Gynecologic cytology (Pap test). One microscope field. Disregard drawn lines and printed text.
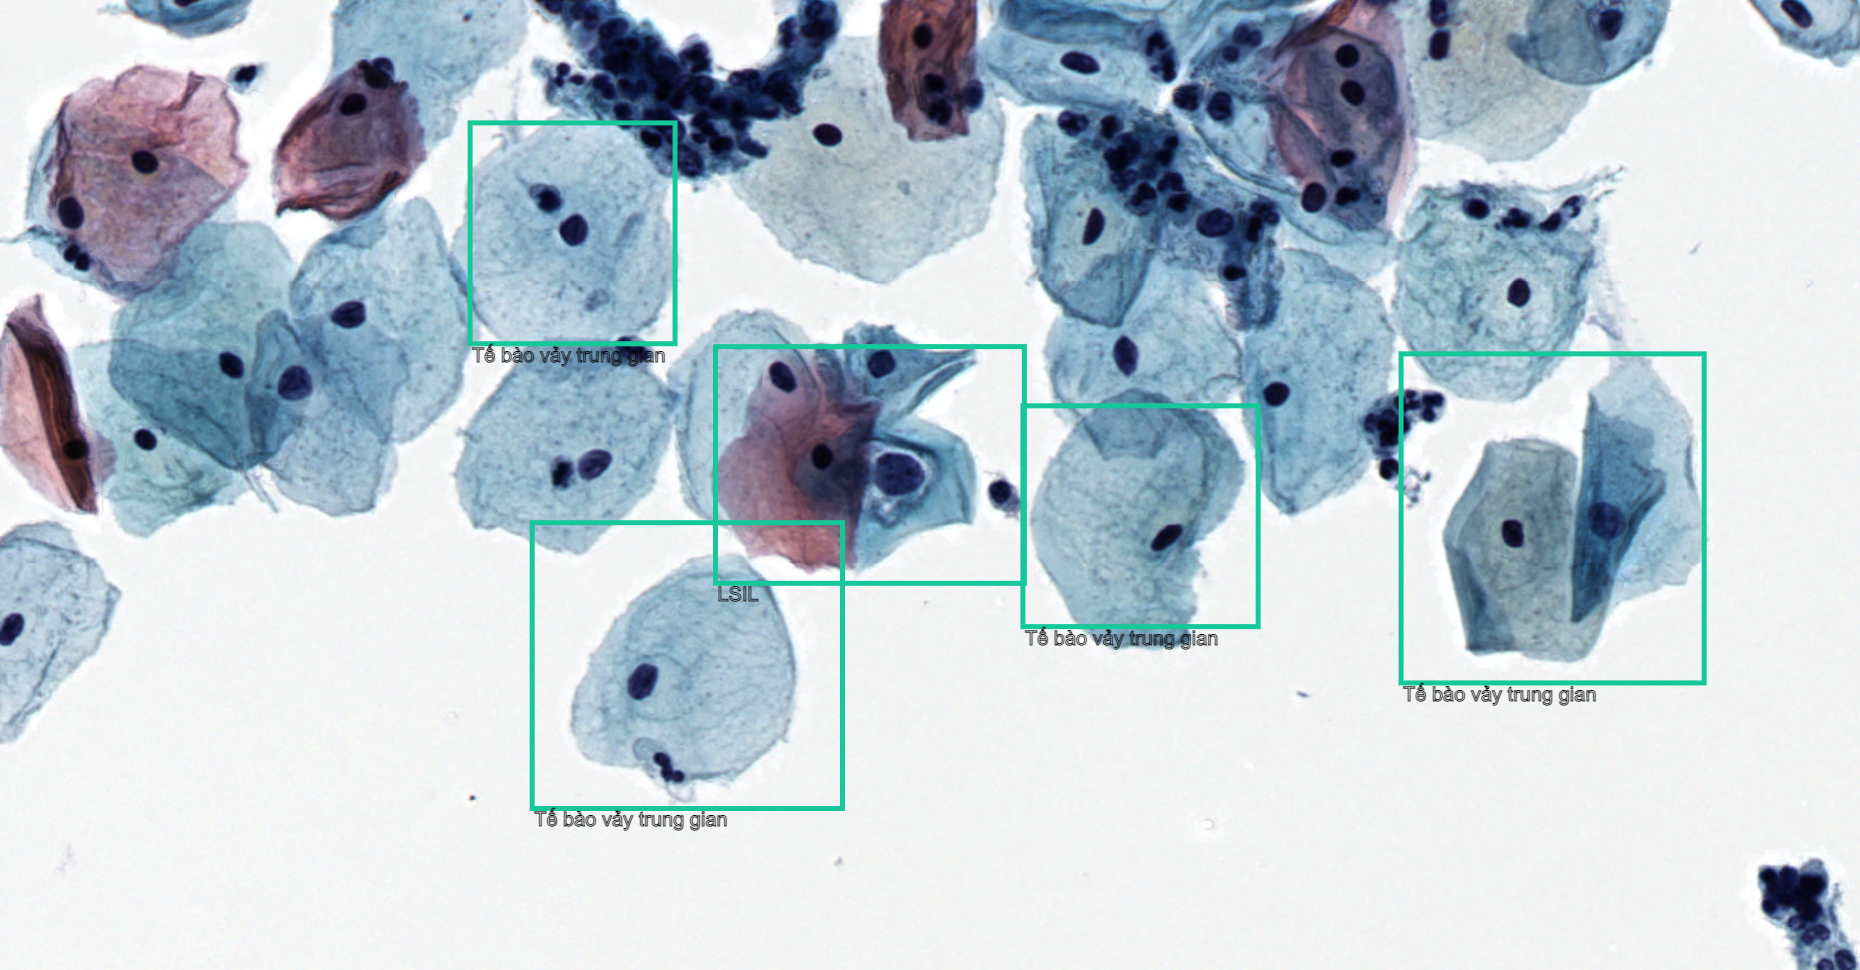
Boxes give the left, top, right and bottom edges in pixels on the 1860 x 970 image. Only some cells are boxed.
1. Superficial squamous cell(s): left=33, top=59, right=290, bottom=299
2. Intermediate squamous cell(s): left=470, top=123, right=675, bottom=344
3. Intermediate squamous cell(s): left=532, top=523, right=843, bottom=808
4. LSIL: left=715, top=347, right=1024, bottom=583
5. Intermediate squamous cell(s): left=1023, top=406, right=1258, bottom=627
6. Intermediate squamous cell(s): left=1401, top=354, right=1704, bottom=683